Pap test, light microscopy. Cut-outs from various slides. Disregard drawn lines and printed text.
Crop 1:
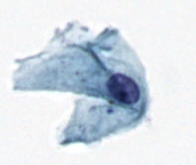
Finding: intermediate squamous cell(s)
Category: normal cellular component
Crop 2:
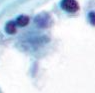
Finding: Trichomonas vaginalis
Category: organism
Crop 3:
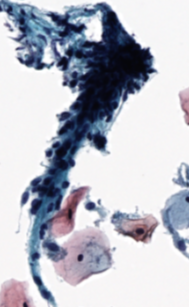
Finding: endocervical glandular cell(s)
Category: normal cellular component
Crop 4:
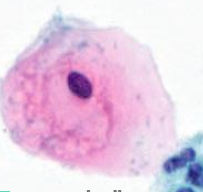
Finding: superficial squamous cell(s)
Category: normal cellular component
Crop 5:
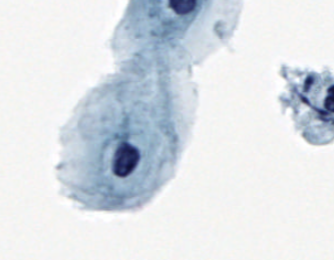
Finding: intermediate squamous cell(s)
Category: normal cellular component
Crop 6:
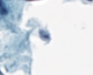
Finding: Trichomonas vaginalis
Category: organism
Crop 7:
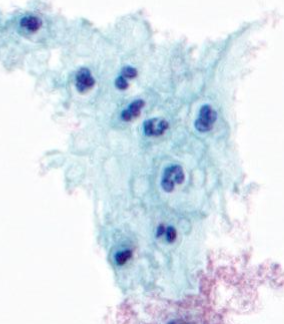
Finding: neutrophil(s)
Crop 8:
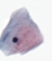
Finding: superficial squamous cell(s)
Category: normal cellular component